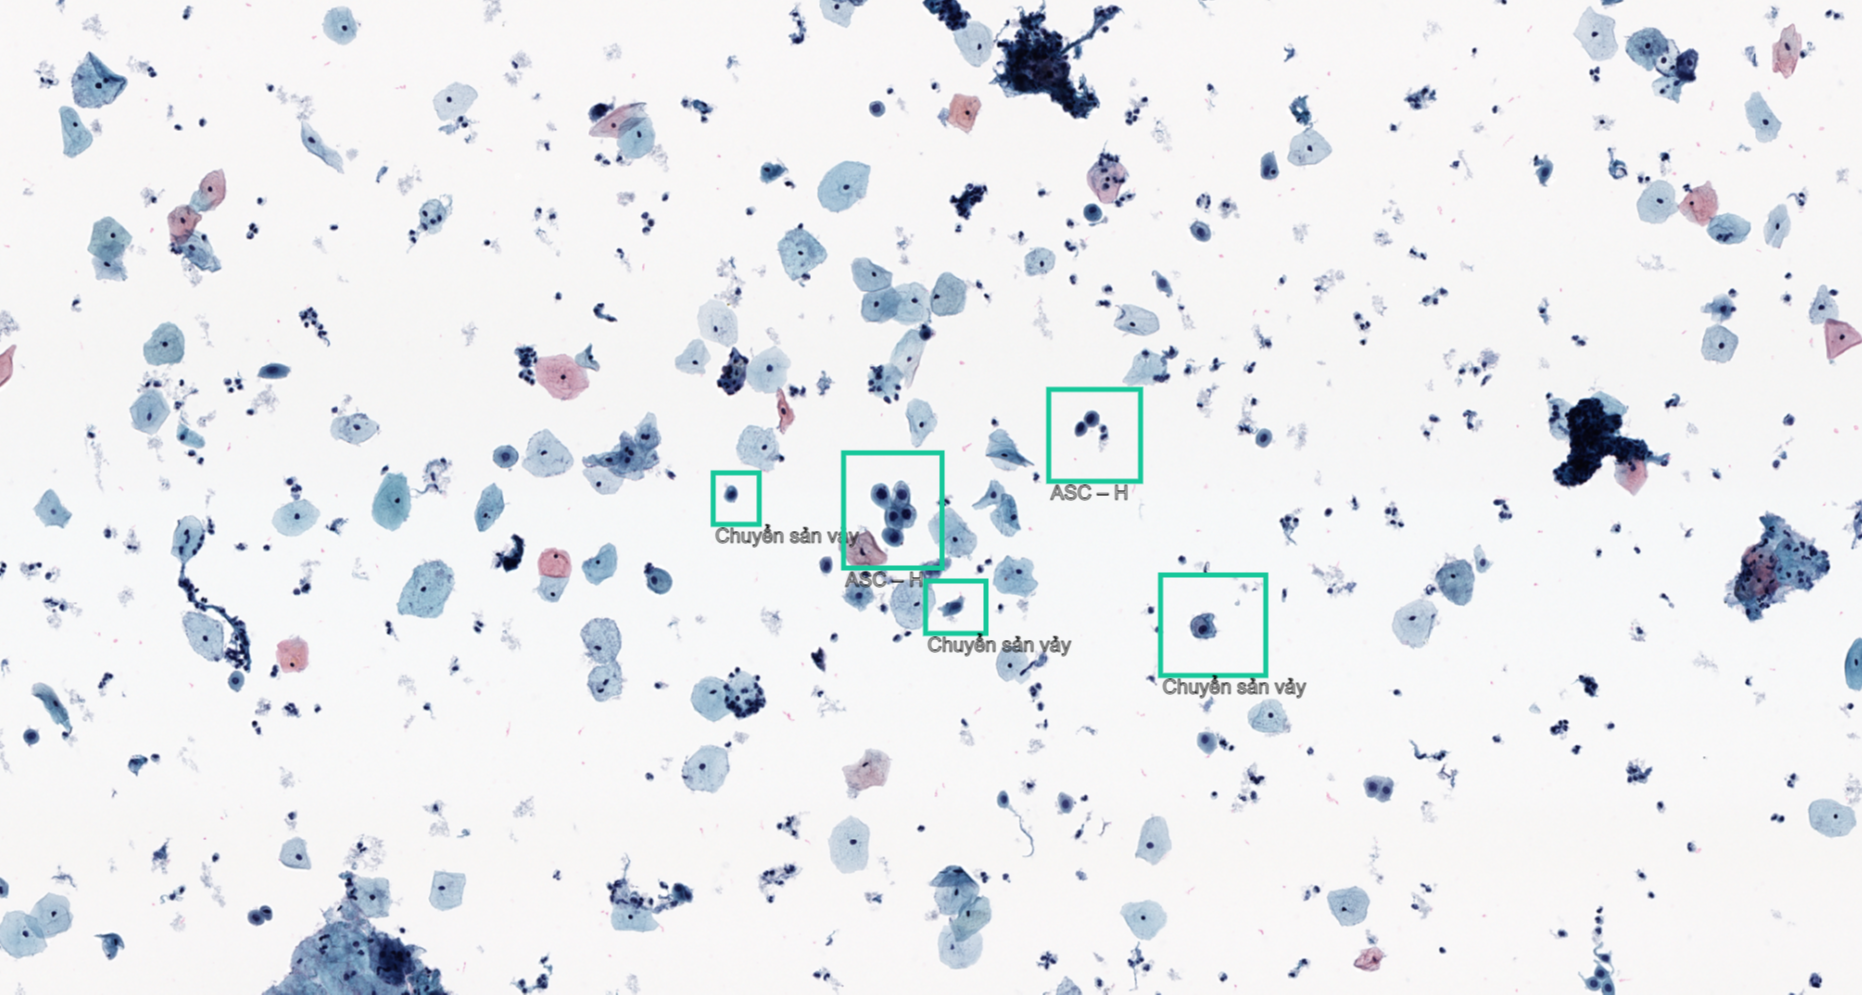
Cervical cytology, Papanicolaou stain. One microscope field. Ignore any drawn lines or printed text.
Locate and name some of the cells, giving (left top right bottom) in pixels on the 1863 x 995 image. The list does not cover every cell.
Superficial squamous cell(s) at (273 630 328 680)